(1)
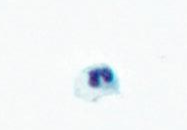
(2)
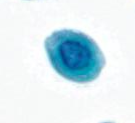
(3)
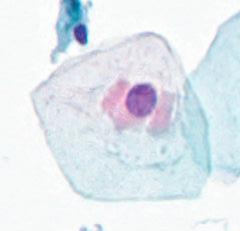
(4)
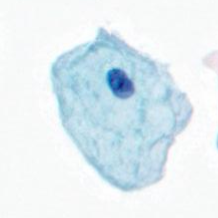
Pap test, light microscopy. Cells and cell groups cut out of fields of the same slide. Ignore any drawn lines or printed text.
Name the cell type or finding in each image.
Image 1: polymorphonuclear neutrophil(s)
Image 2: squamous metaplasia
Image 3: intermediate squamous cell(s)
Image 4: intermediate squamous cell(s)